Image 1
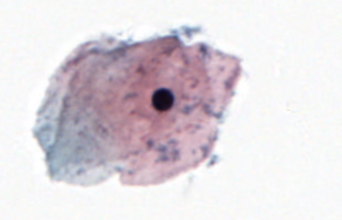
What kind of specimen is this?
Gynecologic cytology (Pap test).
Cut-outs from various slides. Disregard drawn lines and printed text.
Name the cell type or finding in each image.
The finding here is Gardnerella vaginalis.
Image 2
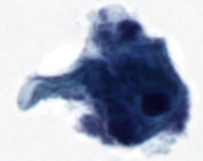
The finding here is Gardnerella vaginalis.
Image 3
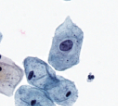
Interpretation: low-grade squamous intraepithelial lesion (LSIL).
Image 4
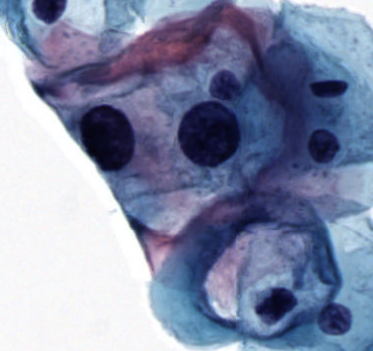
Low-grade squamous intraepithelial lesion (LSIL).
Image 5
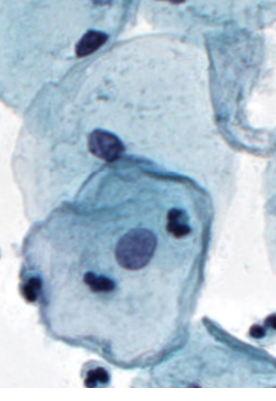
The finding here is intermediate squamous cell(s).
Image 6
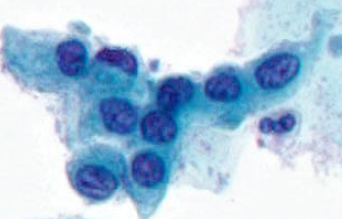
The finding here is atypical squamous cells, cannot exclude HSIL (ASC-H).
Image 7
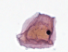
Superficial squamous cell(s).
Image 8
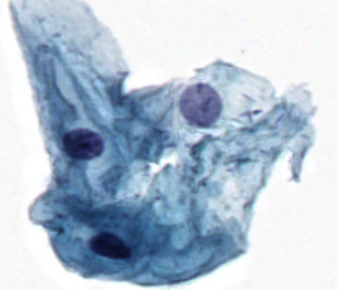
Intermediate squamous cell(s).